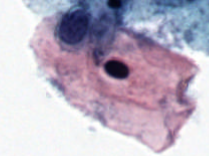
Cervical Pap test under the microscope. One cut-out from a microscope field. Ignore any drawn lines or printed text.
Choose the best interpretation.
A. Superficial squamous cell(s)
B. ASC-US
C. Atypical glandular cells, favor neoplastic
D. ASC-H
A. Superficial squamous cell(s)